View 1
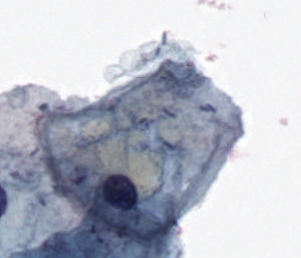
Cervical cytology, Papanicolaou stain.
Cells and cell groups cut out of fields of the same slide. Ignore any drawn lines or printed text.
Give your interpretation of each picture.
Seen here: intermediate squamous cell(s) (category: normal cellular component).
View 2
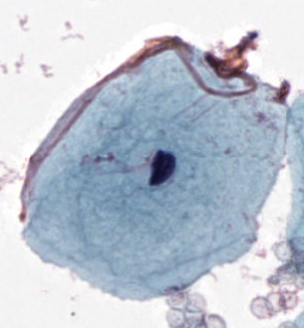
Seen here: intermediate squamous cell(s) (category: normal cellular component).
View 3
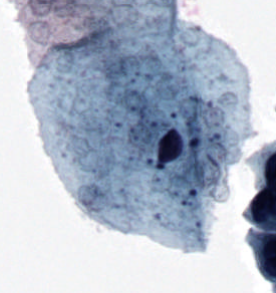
Intermediate squamous cell(s).
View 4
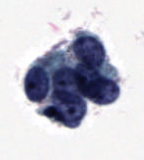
This shows atypical glandular cells, not otherwise specified (AGC-NOS).
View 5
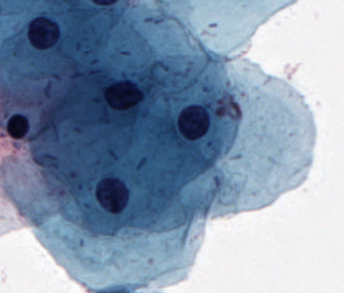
Intermediate squamous cell(s). Category: normal cellular component.
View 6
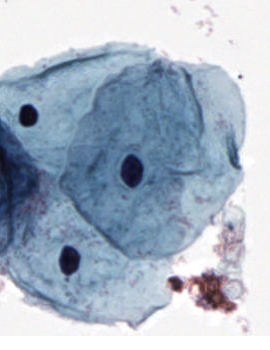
Intermediate squamous cell(s). Category: normal cellular component.
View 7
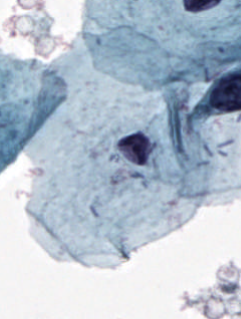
This shows intermediate squamous cell(s).
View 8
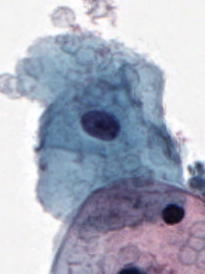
The finding here is intermediate squamous cell(s).